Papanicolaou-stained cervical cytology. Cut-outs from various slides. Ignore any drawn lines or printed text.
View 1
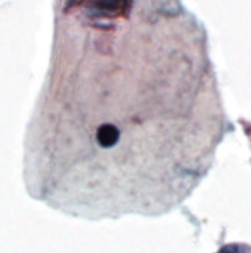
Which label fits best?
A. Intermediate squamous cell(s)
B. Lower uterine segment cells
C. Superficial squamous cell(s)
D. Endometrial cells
C. Superficial squamous cell(s)
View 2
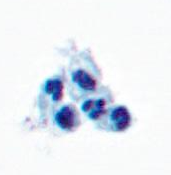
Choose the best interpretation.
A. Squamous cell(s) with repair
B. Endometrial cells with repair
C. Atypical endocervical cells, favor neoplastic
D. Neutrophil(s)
D. Neutrophil(s)
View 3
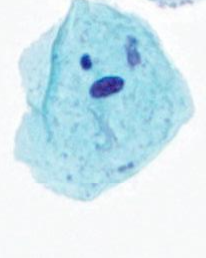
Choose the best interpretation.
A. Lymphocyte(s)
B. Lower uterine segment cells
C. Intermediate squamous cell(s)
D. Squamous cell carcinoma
C. Intermediate squamous cell(s)